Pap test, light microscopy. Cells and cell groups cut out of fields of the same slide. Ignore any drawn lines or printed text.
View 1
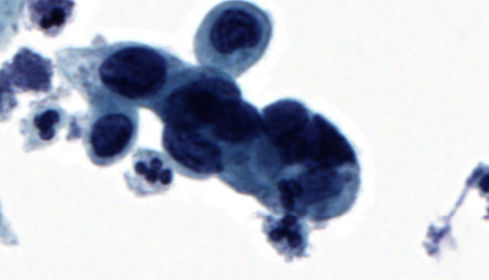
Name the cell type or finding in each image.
Read as HSIL.
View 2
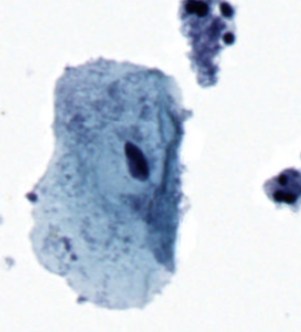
Seen here: Gardnerella vaginalis (category: organism).
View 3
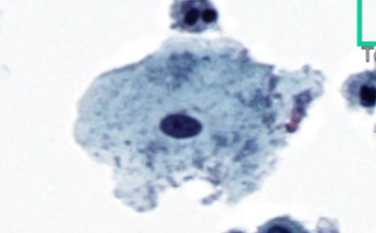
Gardnerella vaginalis. Category: organism.
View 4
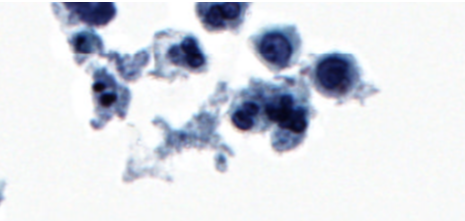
The finding here is polymorphonuclear neutrophil(s).